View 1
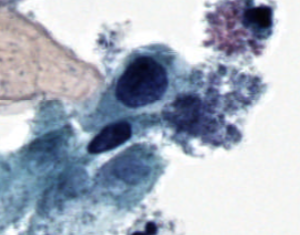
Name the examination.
Gynecologic cytology (Pap test).
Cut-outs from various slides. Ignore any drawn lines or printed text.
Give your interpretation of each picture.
Interpretation: high-grade squamous intraepithelial lesion (HSIL).
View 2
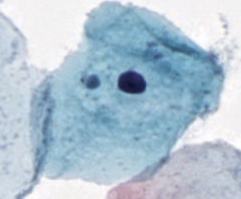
The finding here is superficial squamous cell(s).
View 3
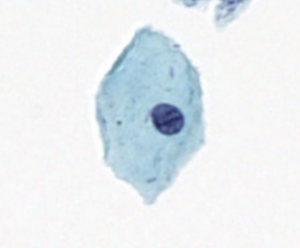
Intermediate squamous cell(s).
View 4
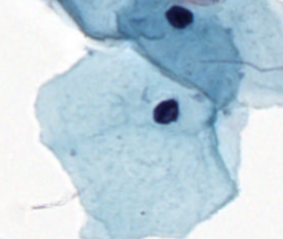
Interpretation: superficial squamous cell(s).
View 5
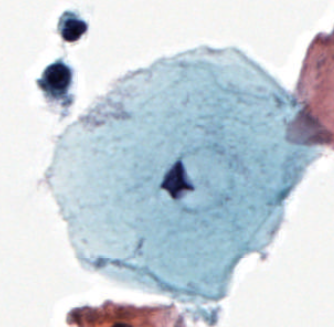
Superficial squamous cell(s). Category: normal cellular component.